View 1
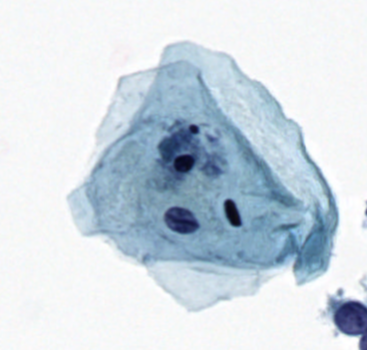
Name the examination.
Gynecologic cytology (Pap test).
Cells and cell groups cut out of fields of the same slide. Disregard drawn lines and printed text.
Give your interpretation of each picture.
Intermediate squamous cell(s). Category: normal cellular component.
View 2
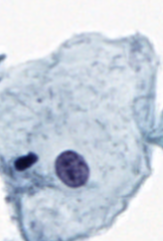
Seen here: intermediate squamous cell(s) (category: normal cellular component).
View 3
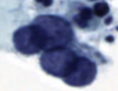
The finding here is high-grade squamous intraepithelial lesion (HSIL).
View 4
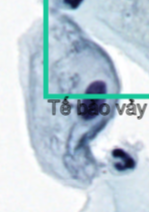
Seen here: intermediate squamous cell(s) (category: normal cellular component).
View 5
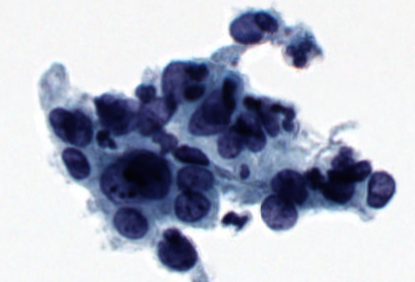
High-grade squamous intraepithelial lesion (HSIL). Category: epithelial cell abnormality, squamous.
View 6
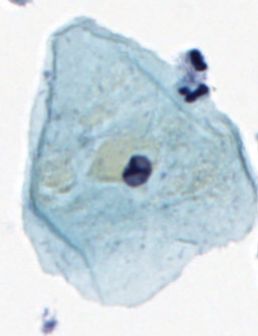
Seen here: intermediate squamous cell(s) (category: normal cellular component).